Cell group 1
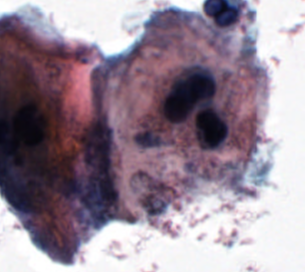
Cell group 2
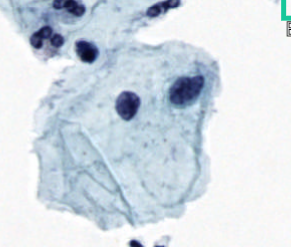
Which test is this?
Pap test, light microscopy.
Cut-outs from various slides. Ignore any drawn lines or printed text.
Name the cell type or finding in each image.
Cell group 1: Gardnerella vaginalis
Cell group 2: intermediate squamous cell(s)